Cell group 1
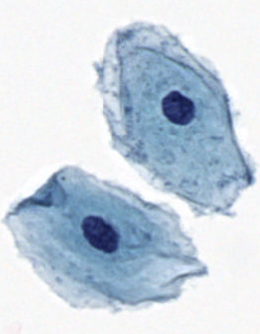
Pap test, light microscopy.
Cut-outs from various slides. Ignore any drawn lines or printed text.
The finding here is intermediate squamous cell(s).
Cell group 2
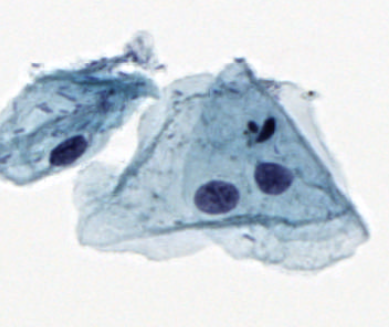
The finding here is intermediate squamous cell(s).
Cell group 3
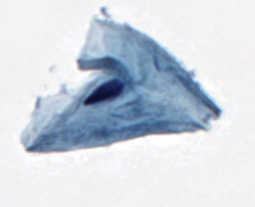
Intermediate squamous cell(s).
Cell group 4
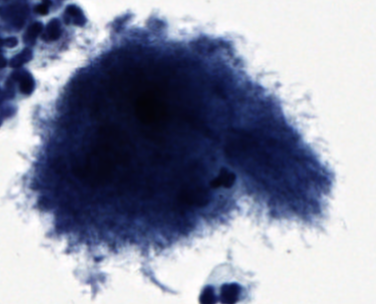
This shows Actinomyces spp.
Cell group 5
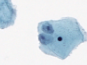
This shows Trichomonas vaginalis.
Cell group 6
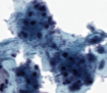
This shows Gardnerella vaginalis.
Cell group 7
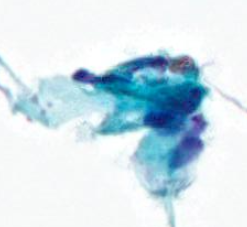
Squamous metaplasia.
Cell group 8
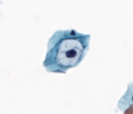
Read as low-grade squamous intraepithelial lesion (LSIL).